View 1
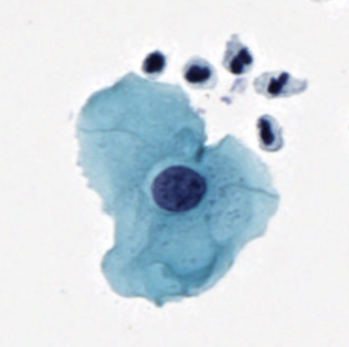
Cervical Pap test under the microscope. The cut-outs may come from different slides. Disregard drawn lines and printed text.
Finding: intermediate squamous cell(s)
Category: normal cellular component
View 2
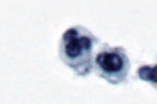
Finding: polymorphonuclear neutrophil(s)
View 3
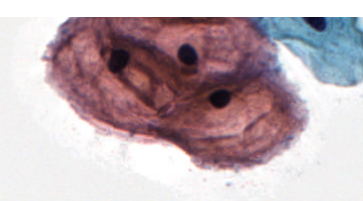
Finding: superficial squamous cell(s)
Category: normal cellular component